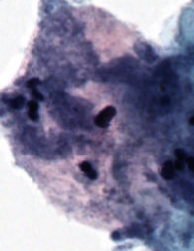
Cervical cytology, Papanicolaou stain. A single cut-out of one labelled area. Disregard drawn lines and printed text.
{"finding": "Gardnerella vaginalis", "category": "organism"}